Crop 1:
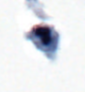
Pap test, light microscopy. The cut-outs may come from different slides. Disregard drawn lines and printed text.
Read as polymorphonuclear neutrophil(s).
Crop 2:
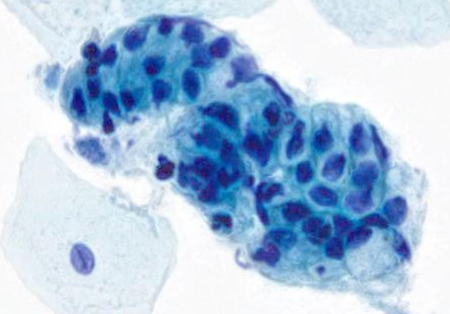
The finding here is endocervical cell(s).